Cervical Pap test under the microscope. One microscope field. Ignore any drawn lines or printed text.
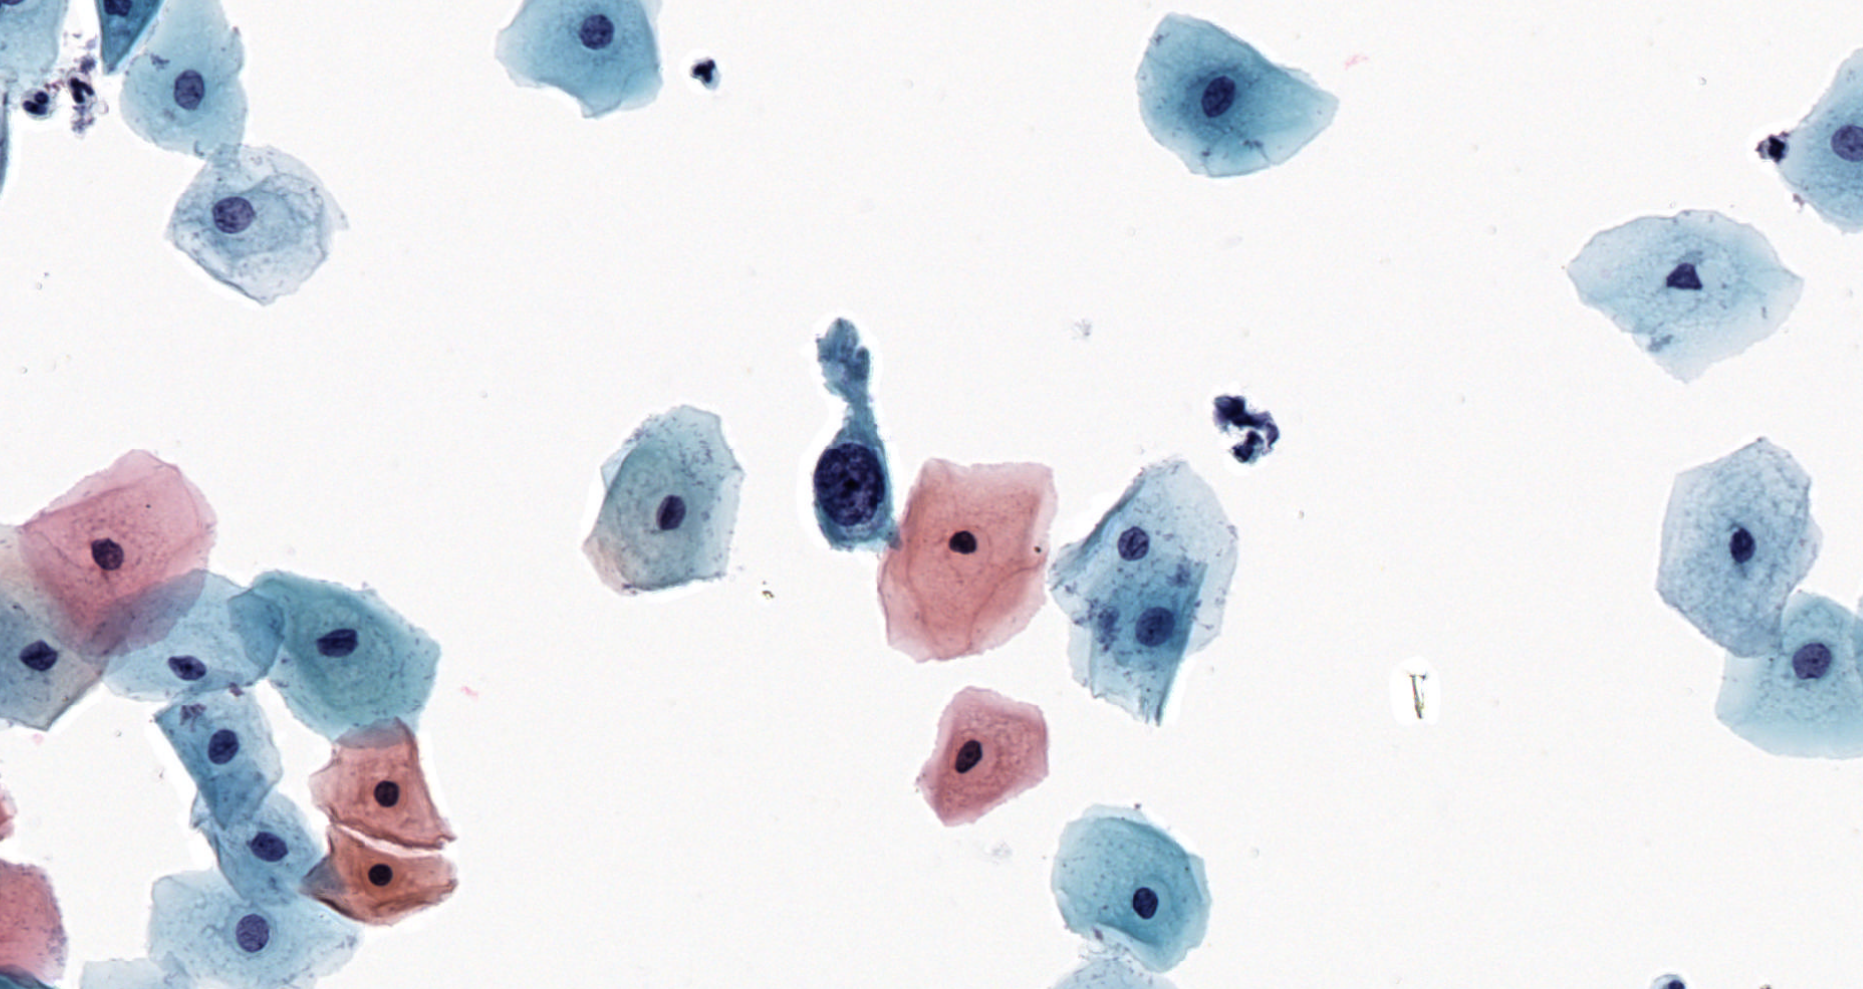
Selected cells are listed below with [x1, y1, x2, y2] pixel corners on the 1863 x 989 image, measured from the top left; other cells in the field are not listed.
1. Superficial squamous cell(s): [289, 698, 496, 948]
2. Superficial squamous cell(s): [568, 386, 779, 621]
3. HSIL: [795, 294, 935, 586]
4. Superficial squamous cell(s): [869, 392, 1088, 681]
5. ASC-US: [912, 663, 1078, 837]
6. Superficial squamous cell(s): [1633, 433, 1840, 663]